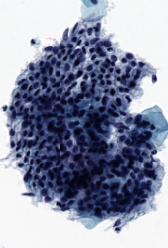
Papanicolaou-stained cervical cytology.
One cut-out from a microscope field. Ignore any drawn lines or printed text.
{"finding": "endocervical cell(s)", "category": "normal cellular component"}